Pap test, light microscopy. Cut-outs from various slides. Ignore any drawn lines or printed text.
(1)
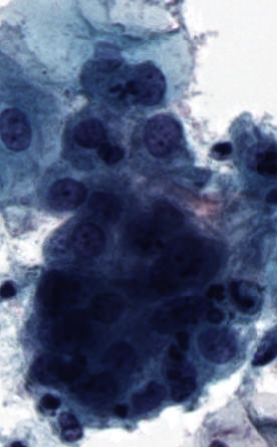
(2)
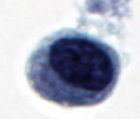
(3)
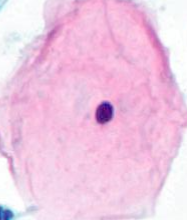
Image 1: atypical squamous cells of undetermined significance (ASC-US)
Image 2: atypical squamous cells, cannot exclude HSIL (ASC-H)
Image 3: superficial squamous cell(s)